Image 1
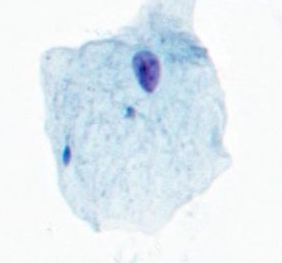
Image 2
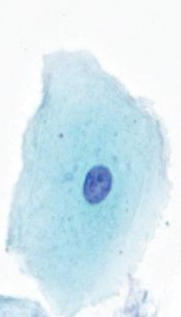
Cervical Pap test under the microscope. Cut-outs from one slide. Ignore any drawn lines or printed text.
Image 1: intermediate squamous cell(s)
Image 2: intermediate squamous cell(s)